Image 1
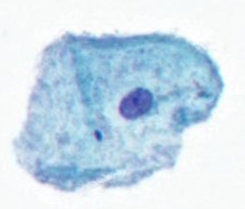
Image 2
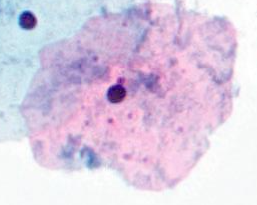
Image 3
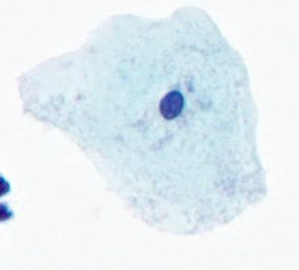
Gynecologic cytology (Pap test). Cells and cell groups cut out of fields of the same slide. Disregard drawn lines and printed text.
Image 1: shift in flora suggestive of bacterial vaginosis
Image 2: superficial squamous cell(s)
Image 3: intermediate squamous cell(s)